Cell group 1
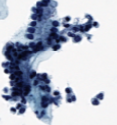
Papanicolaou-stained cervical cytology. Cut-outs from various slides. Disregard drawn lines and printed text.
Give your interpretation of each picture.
Read as endocervical cell(s).
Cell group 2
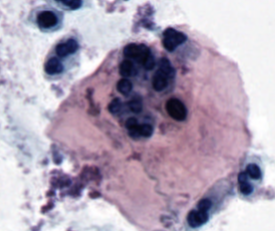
The finding here is Gardnerella vaginalis.
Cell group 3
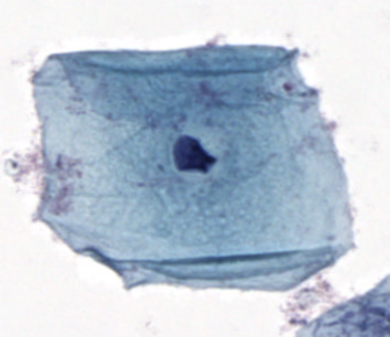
Intermediate squamous cell(s).
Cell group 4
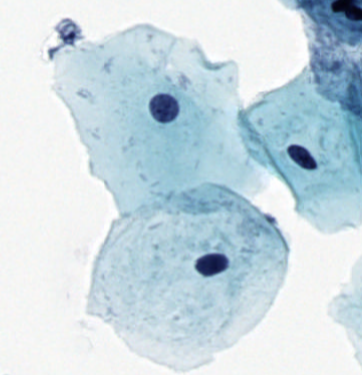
This shows intermediate squamous cell(s).
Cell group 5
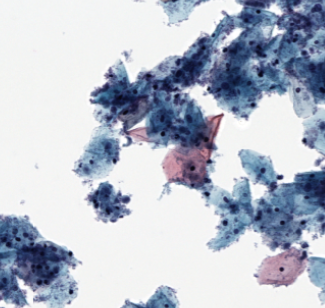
Interpretation: Gardnerella vaginalis.
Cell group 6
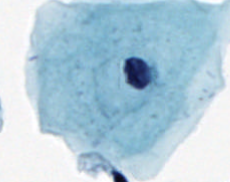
Interpretation: intermediate squamous cell(s).